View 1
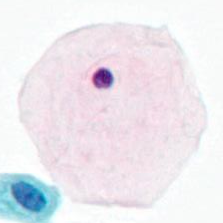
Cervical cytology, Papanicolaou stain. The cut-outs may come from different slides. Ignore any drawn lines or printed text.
Finding: superficial squamous cell(s)
Category: normal cellular component
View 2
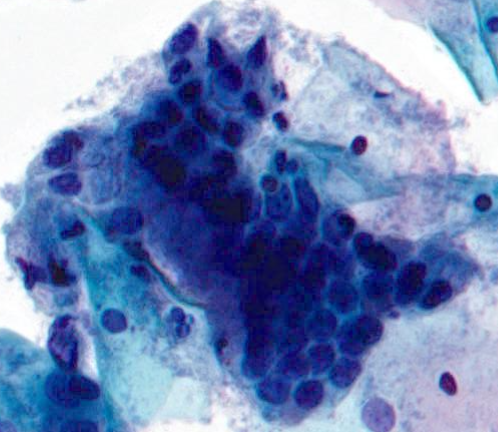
Finding: endocervical cell(s)
Category: normal cellular component
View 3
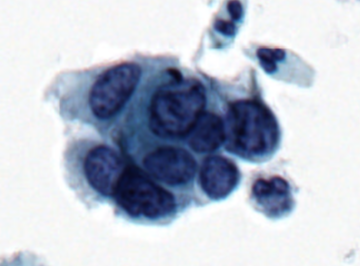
Finding: HSIL
Category: epithelial cell abnormality, squamous
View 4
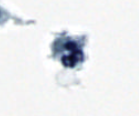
Finding: neutrophil(s)